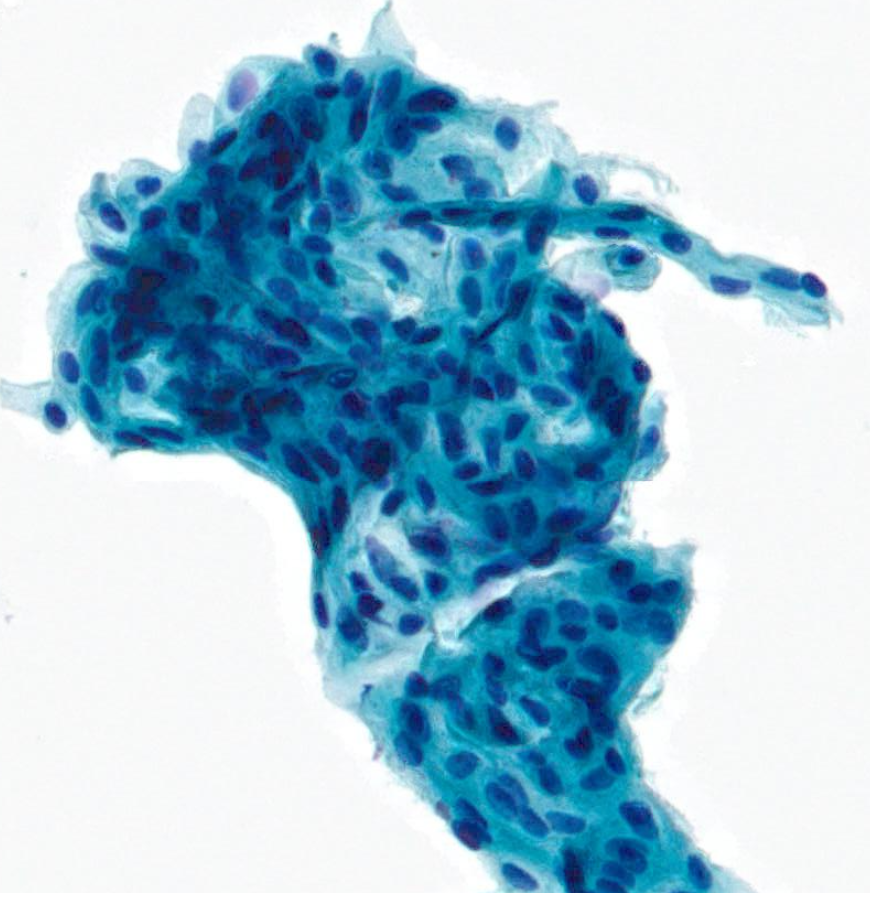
Cervical Pap test under the microscope.
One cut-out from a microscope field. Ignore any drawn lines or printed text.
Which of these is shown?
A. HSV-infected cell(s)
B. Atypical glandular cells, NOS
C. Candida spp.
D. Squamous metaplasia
D. Squamous metaplasia